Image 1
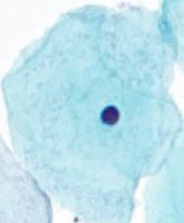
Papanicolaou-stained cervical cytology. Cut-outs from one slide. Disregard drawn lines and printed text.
Finding: superficial squamous cell(s)
Category: normal cellular component
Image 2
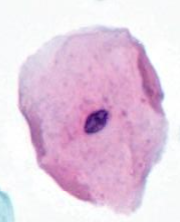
Finding: superficial squamous cell(s)
Category: normal cellular component
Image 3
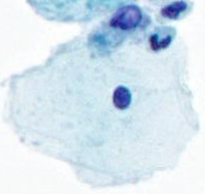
Finding: superficial squamous cell(s)
Category: normal cellular component
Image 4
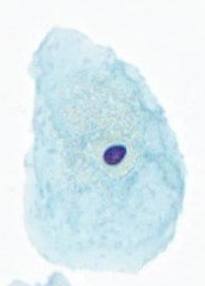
Finding: superficial squamous cell(s)
Category: normal cellular component
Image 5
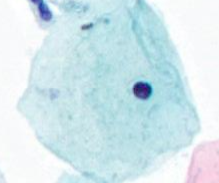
Finding: superficial squamous cell(s)
Category: normal cellular component